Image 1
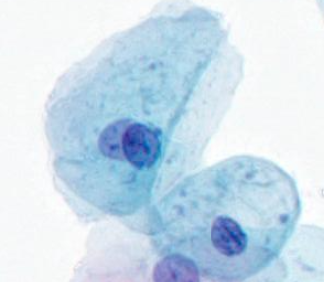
Cervical cytology, Papanicolaou stain.
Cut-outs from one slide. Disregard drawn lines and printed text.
This shows intermediate squamous cell(s).
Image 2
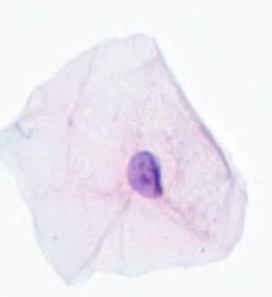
Interpretation: intermediate squamous cell(s).
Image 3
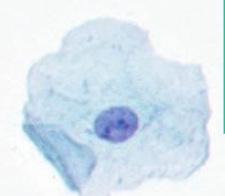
This shows intermediate squamous cell(s).
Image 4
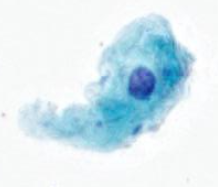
ASC-US.